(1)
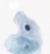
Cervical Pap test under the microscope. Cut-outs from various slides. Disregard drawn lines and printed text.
Finding: squamous cell(s) with a perinuclear halo
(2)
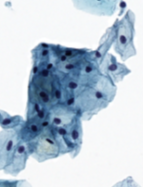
Finding: intermediate squamous cell(s)
Category: normal cellular component
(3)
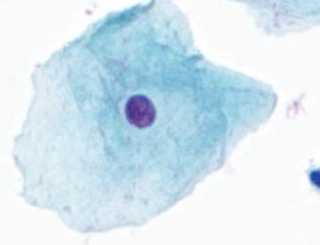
Finding: superficial squamous cell(s)
Category: normal cellular component
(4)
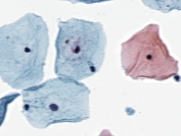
Finding: superficial squamous cell(s)
Category: normal cellular component
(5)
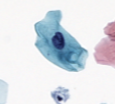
Finding: ASC-US
Category: epithelial cell abnormality, squamous